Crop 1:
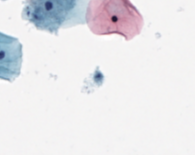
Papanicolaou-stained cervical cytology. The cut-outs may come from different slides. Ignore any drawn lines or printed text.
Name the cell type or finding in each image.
Seen here: Trichomonas vaginalis (category: organism).
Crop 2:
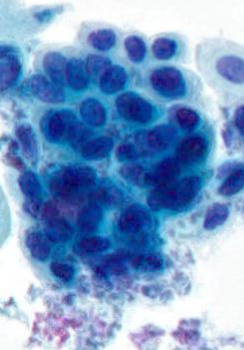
Atypical squamous cells, cannot exclude HSIL (ASC-H).
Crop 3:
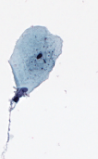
Seen here: intermediate squamous cell(s) (category: normal cellular component).
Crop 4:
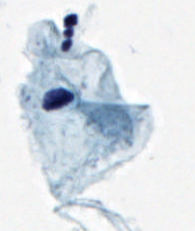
Read as intermediate squamous cell(s).